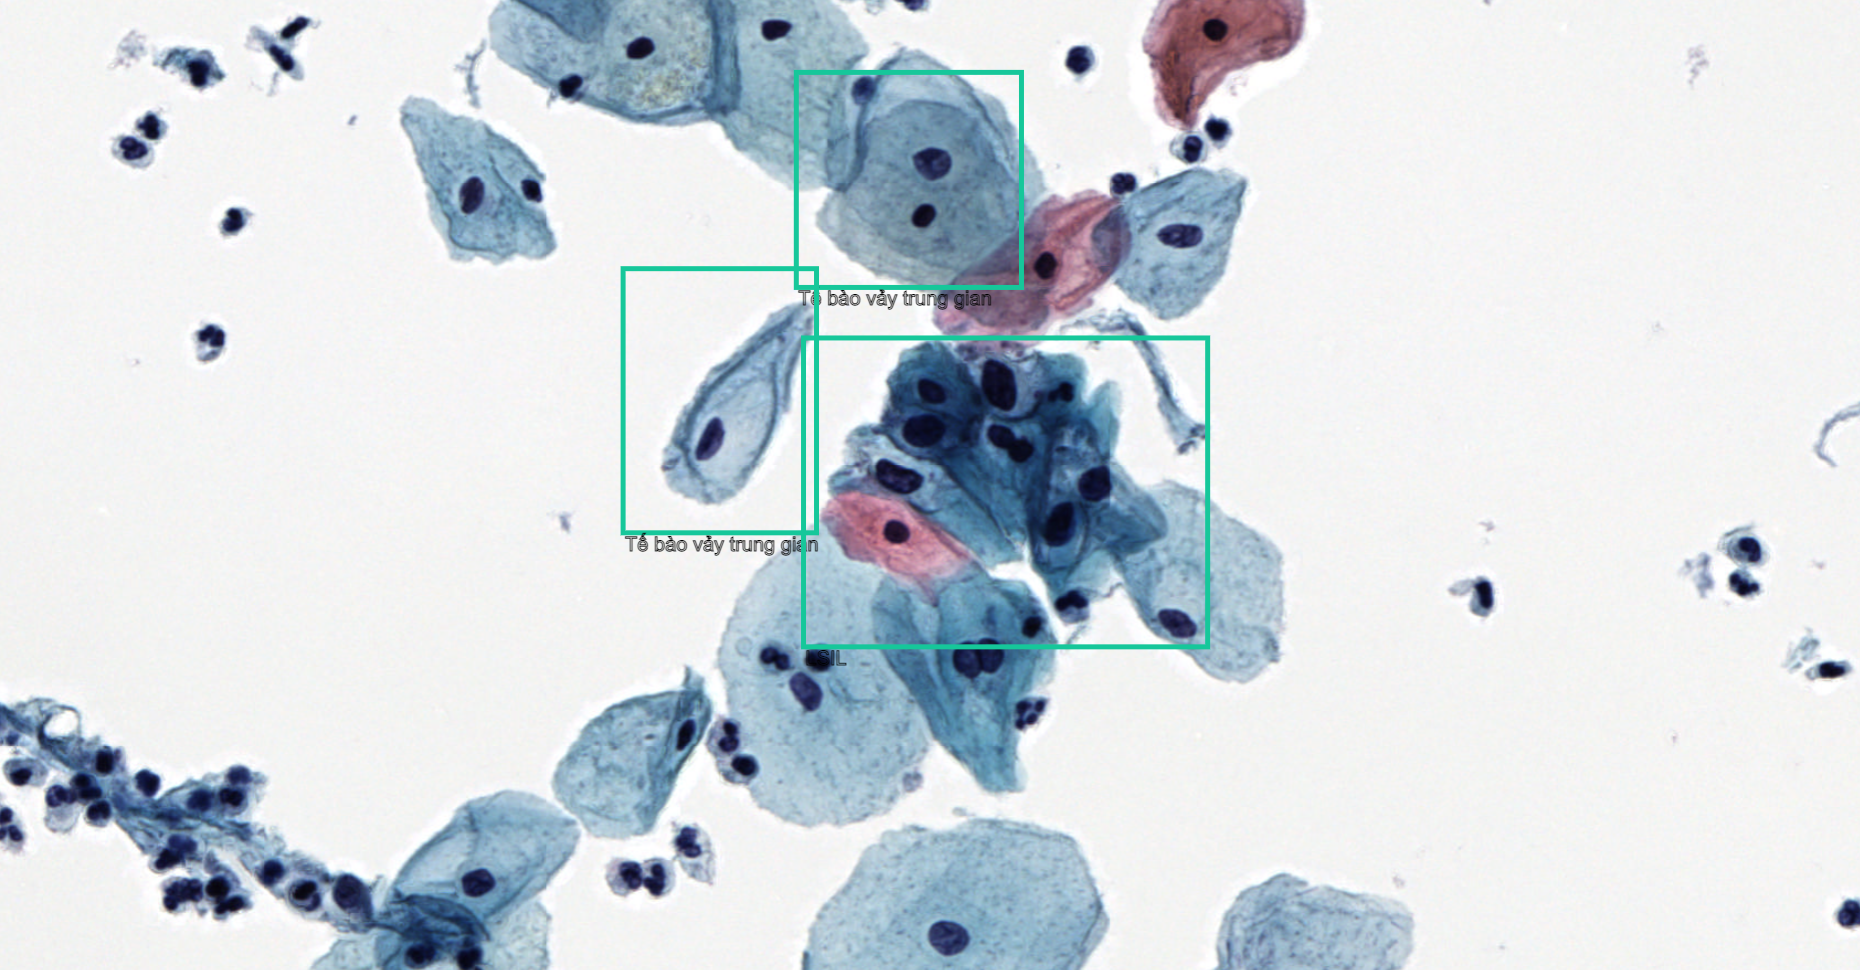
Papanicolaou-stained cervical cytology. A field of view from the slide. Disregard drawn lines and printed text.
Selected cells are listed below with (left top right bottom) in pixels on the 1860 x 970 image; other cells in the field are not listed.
- (88 95 170 195): neutrophil(s)
- (623 269 817 533): intermediate squamous cell(s)
- (796 72 1021 287): intermediate squamous cell(s)
- (804 338 1208 647): LSIL